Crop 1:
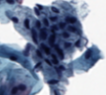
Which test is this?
Papanicolaou-stained cervical cytology.
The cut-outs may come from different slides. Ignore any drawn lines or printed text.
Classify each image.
Endocervical glandular cell(s).
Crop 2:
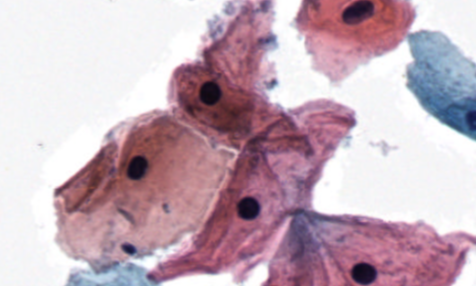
Superficial squamous cell(s). Category: normal cellular component.
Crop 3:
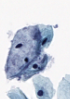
Interpretation: shift in flora suggestive of bacterial vaginosis.
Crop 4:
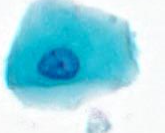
Squamous metaplasia. Category: non-neoplastic finding.